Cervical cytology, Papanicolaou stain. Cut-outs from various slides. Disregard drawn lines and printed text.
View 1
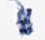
The finding here is polymorphonuclear neutrophil(s).
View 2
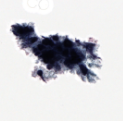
Read as high-grade squamous intraepithelial lesion (HSIL).
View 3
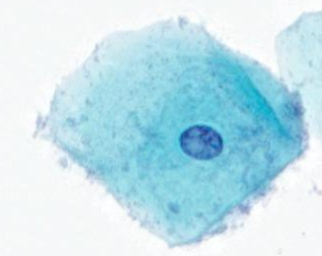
This shows intermediate squamous cell(s).
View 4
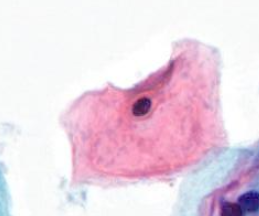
Superficial squamous cell(s). Category: normal cellular component.
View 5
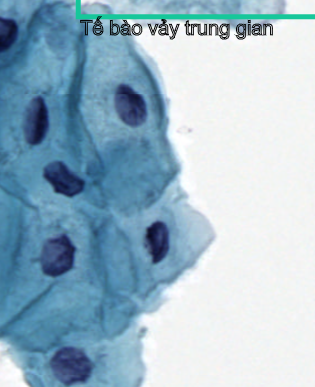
Read as ASC-US.
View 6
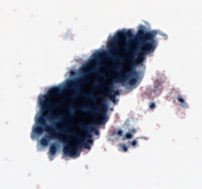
Squamous metaplasia. Category: non-neoplastic finding.